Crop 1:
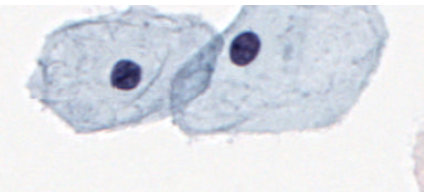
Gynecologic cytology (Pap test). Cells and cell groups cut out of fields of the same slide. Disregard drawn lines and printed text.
Intermediate squamous cell(s). Category: normal cellular component.
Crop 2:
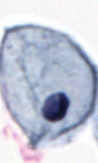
Seen here: intermediate squamous cell(s) (category: normal cellular component).